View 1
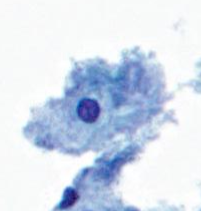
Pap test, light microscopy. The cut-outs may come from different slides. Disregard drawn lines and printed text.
Gardnerella vaginalis. Category: organism.
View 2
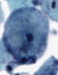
The finding here is Gardnerella vaginalis.
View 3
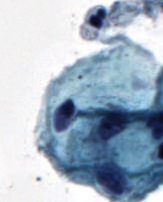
Intermediate squamous cell(s).
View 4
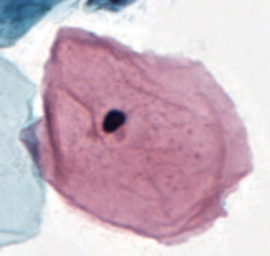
Read as superficial squamous cell(s).
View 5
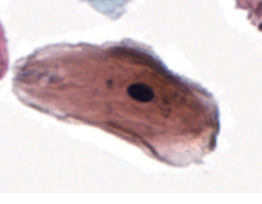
Superficial squamous cell(s).